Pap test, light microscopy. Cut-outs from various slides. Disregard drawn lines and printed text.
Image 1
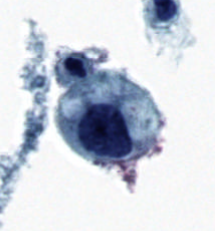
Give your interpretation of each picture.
This shows HSIL.
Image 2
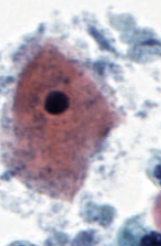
Shift in flora suggestive of bacterial vaginosis. Category: organism.
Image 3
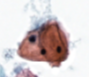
Superficial squamous cell(s).